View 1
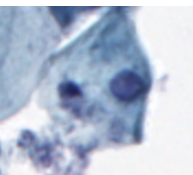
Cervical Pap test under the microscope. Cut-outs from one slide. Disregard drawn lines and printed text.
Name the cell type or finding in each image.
This shows intermediate squamous cell(s).
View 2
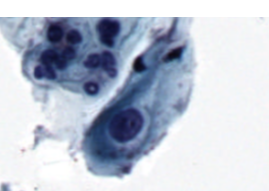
Seen here: LSIL (category: epithelial cell abnormality, squamous).
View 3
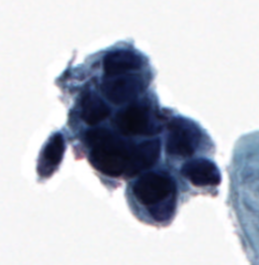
Read as atypical glandular cells, NOS.
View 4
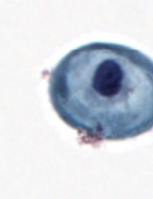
Seen here: ASC-US (category: epithelial cell abnormality, squamous).
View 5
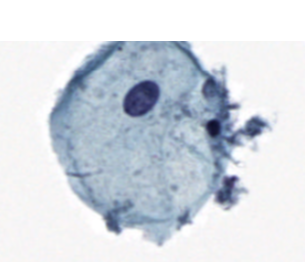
The finding here is intermediate squamous cell(s).
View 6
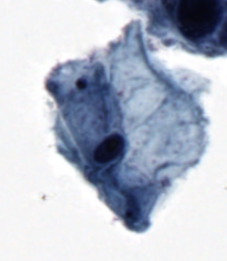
The finding here is superficial squamous cell(s).
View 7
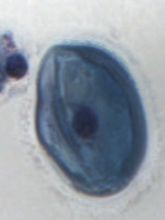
Read as ASC-US.
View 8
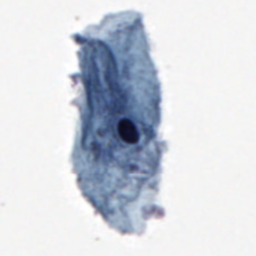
Seen here: superficial squamous cell(s) (category: normal cellular component).